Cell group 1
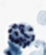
Gynecologic cytology (Pap test).
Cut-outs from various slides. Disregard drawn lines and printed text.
Polymorphonuclear neutrophil(s).
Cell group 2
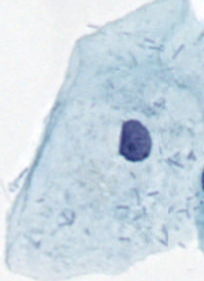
Seen here: intermediate squamous cell(s) (category: normal cellular component).
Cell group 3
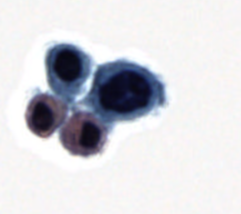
Interpretation: HSIL.
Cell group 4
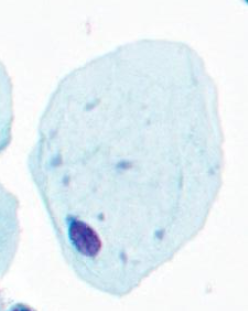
The finding here is intermediate squamous cell(s).
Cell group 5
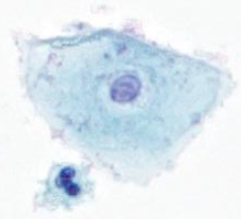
Read as intermediate squamous cell(s).
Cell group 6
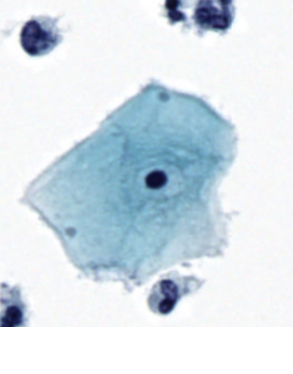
Superficial squamous cell(s).
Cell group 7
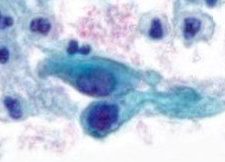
This shows squamous metaplasia.
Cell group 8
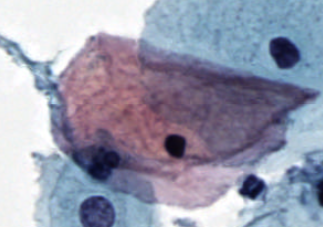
Seen here: superficial squamous cell(s) (category: normal cellular component).